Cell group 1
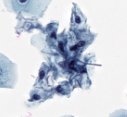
Gynecologic cytology (Pap test).
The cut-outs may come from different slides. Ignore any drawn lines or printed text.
{"finding": "Candida spp.", "category": "organism"}
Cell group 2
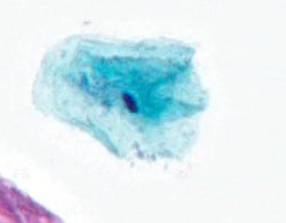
{"finding": "superficial squamous cell(s)", "category": "normal cellular component"}
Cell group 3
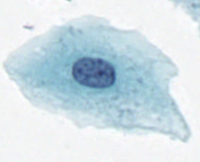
{"finding": "intermediate squamous cell(s)", "category": "normal cellular component"}
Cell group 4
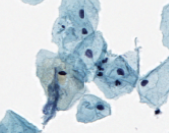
{"finding": "intermediate squamous cell(s)", "category": "normal cellular component"}
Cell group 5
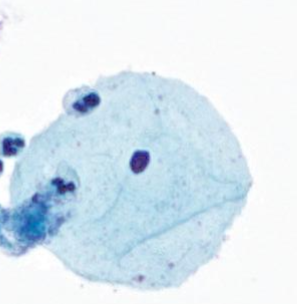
{"finding": "superficial squamous cell(s)", "category": "normal cellular component"}